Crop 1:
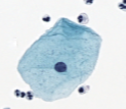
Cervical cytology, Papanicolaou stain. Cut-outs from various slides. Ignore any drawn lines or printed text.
The finding here is intermediate squamous cell(s).
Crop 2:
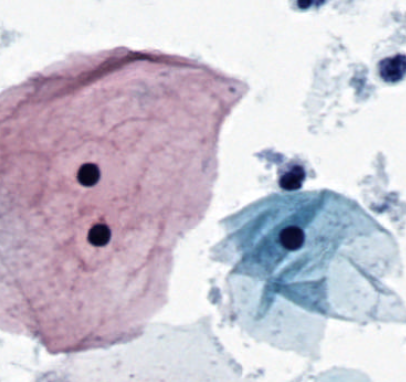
Seen here: superficial squamous cell(s) (category: normal cellular component).
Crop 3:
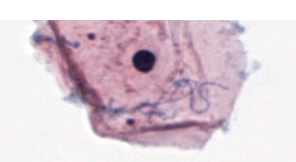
This shows superficial squamous cell(s).
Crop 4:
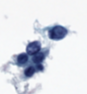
This shows HSIL.
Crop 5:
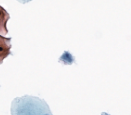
Interpretation: Trichomonas vaginalis.